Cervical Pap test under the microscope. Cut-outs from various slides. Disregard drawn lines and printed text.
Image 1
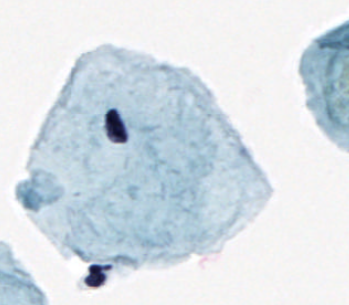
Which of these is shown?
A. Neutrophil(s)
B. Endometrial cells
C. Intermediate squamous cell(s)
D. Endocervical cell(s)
C. Intermediate squamous cell(s)
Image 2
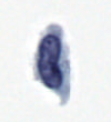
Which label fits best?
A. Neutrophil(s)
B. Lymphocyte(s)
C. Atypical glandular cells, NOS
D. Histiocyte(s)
D. Histiocyte(s)